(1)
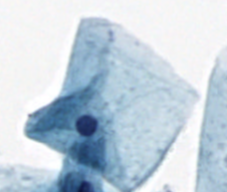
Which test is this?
Papanicolaou-stained cervical cytology.
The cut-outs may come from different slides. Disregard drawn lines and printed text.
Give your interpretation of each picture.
This shows intermediate squamous cell(s).
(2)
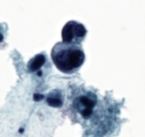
Seen here: atypical endocervical cells, not otherwise specified (category: epithelial cell abnormality, glandular).
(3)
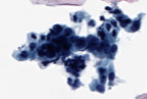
Endocervical cell(s). Category: normal cellular component.
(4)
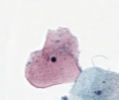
Interpretation: superficial squamous cell(s).
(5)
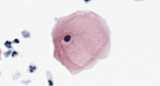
Seen here: superficial squamous cell(s) (category: normal cellular component).
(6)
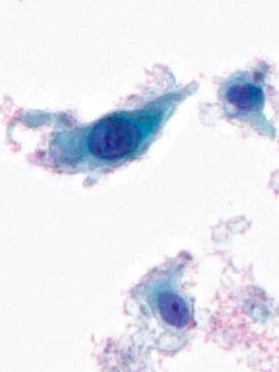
Interpretation: high-grade squamous intraepithelial lesion (HSIL).